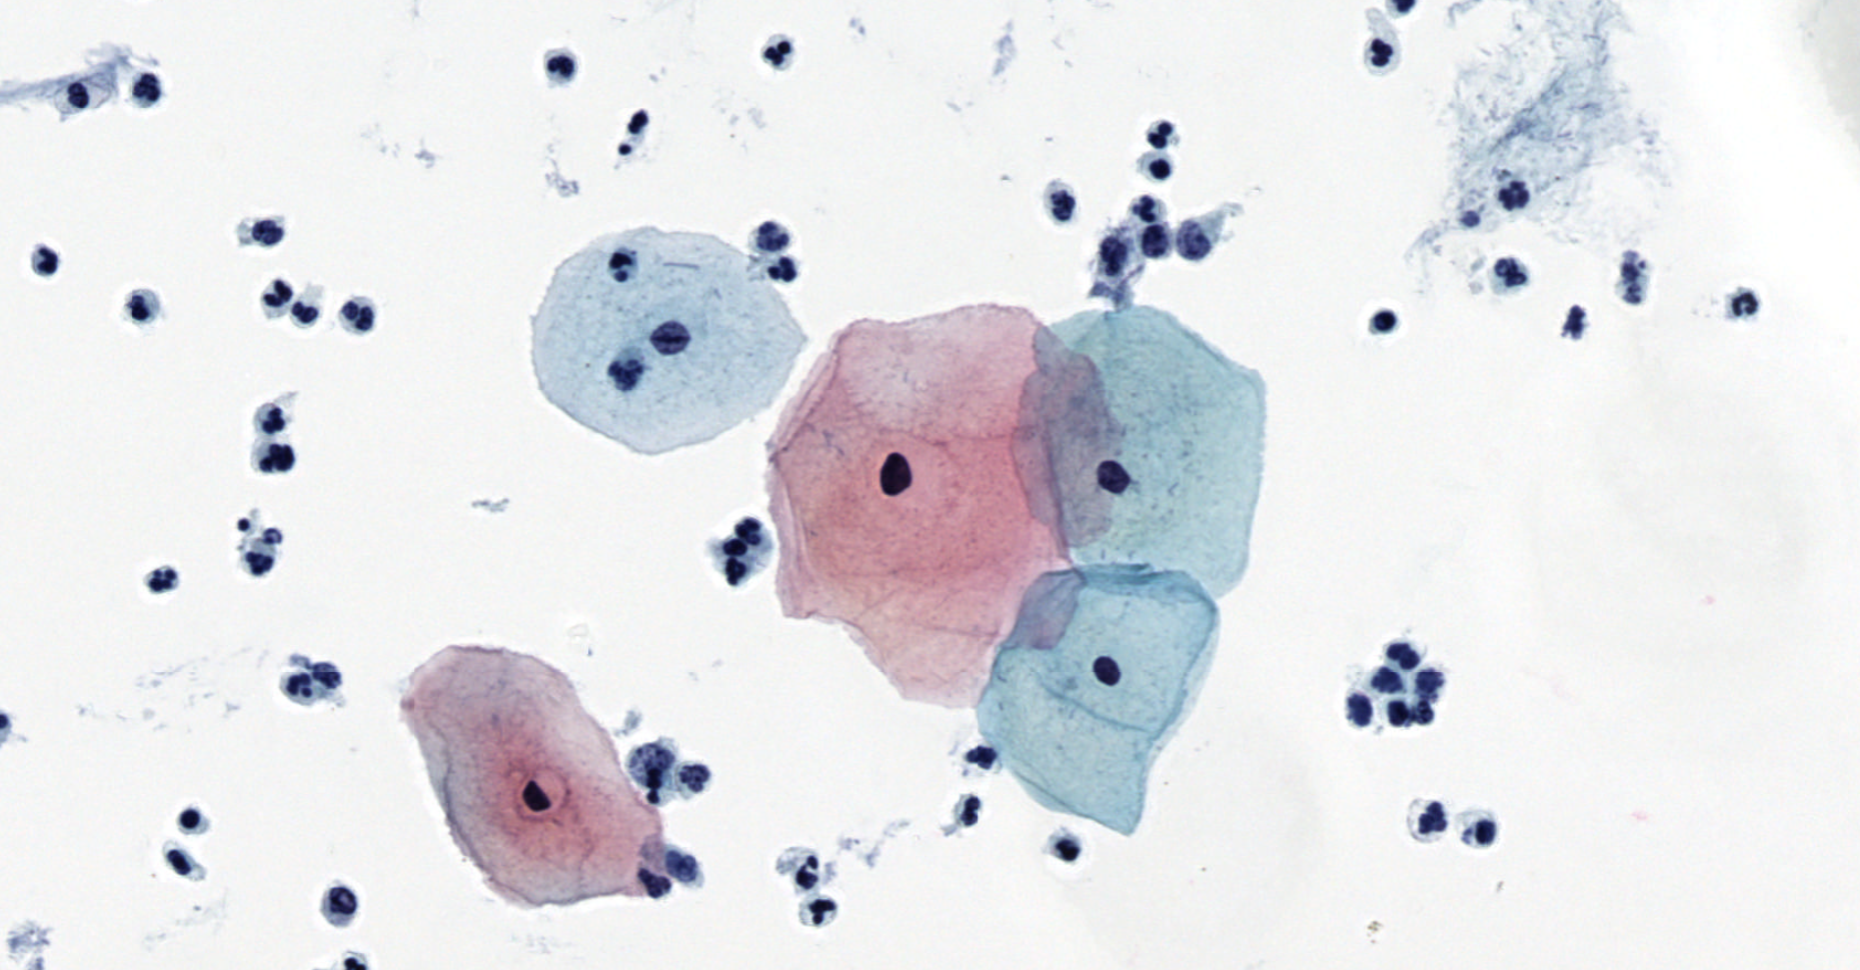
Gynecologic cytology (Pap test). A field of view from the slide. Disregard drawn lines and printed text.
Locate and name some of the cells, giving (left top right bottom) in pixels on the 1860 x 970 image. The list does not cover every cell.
Superficial squamous cell(s) at (282 648 736 952)
Intermediate squamous cell(s) at (367 174 868 477)